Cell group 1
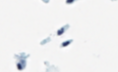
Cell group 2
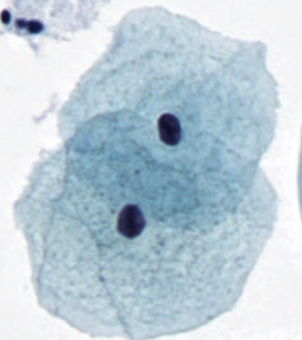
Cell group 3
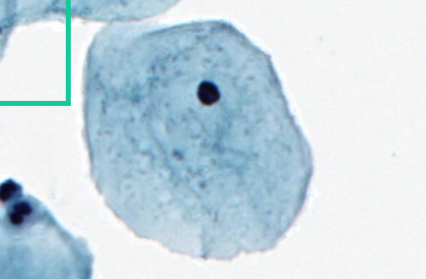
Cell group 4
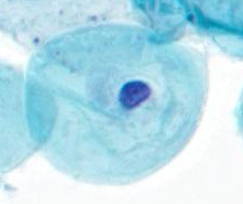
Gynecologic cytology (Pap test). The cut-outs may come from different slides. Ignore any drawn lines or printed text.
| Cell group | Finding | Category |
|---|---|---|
| 1 | endocervical cell(s) | normal cellular component |
| 2 | superficial squamous cell(s) | normal cellular component |
| 3 | superficial squamous cell(s) | normal cellular component |
| 4 | intermediate squamous cell(s) | normal cellular component |